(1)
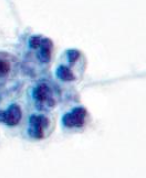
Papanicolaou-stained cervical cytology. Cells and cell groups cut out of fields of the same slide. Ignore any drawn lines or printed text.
Read as polymorphonuclear neutrophil(s).
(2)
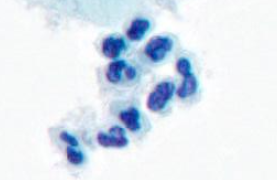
Polymorphonuclear neutrophil(s).
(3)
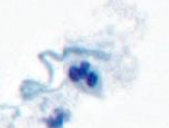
This shows polymorphonuclear neutrophil(s).
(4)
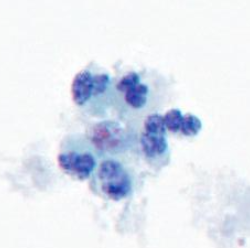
The finding here is polymorphonuclear neutrophil(s).
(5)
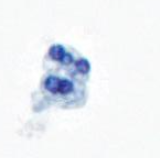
Read as polymorphonuclear neutrophil(s).
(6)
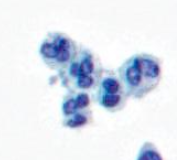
Polymorphonuclear neutrophil(s).
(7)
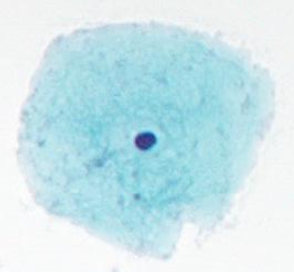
This shows superficial squamous cell(s).
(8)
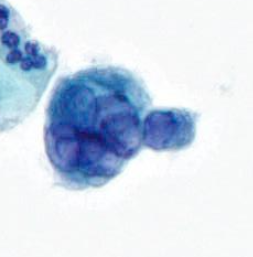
Read as HSV-infected cell(s).